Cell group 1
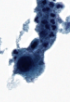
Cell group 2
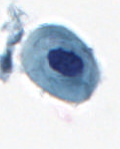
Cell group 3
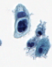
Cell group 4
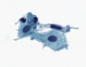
Papanicolaou-stained cervical cytology.
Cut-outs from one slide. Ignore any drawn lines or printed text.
Cell group 1: HSIL
Cell group 2: parabasal cell(s)
Cell group 3: HSIL
Cell group 4: parabasal cell(s)